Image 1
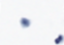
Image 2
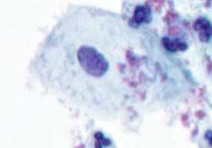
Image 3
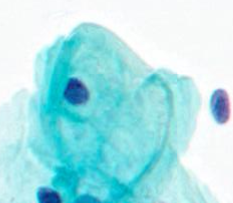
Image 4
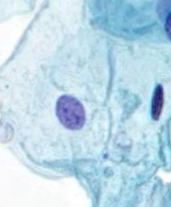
Gynecologic cytology (Pap test).
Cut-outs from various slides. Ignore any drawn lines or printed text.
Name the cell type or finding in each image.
Image 1: Trichomonas vaginalis
Image 2: intermediate squamous cell(s)
Image 3: superficial squamous cell(s)
Image 4: intermediate squamous cell(s)